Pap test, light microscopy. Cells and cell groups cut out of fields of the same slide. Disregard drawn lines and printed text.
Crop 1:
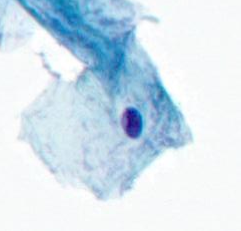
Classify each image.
This shows atypical squamous cells of undetermined significance (ASC-US).
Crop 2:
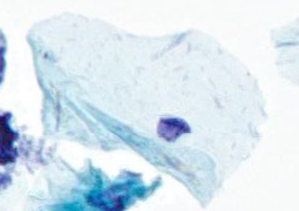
Atypical squamous cells of undetermined significance (ASC-US).
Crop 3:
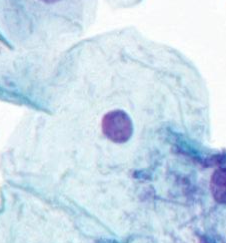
Seen here: atypical squamous cells of undetermined significance (ASC-US) (category: epithelial cell abnormality, squamous).
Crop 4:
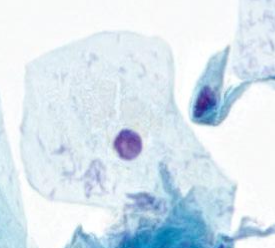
Interpretation: atypical squamous cells of undetermined significance (ASC-US).
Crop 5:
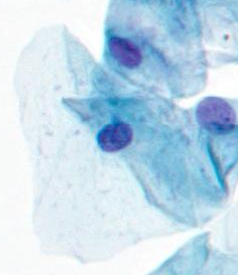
LSIL.
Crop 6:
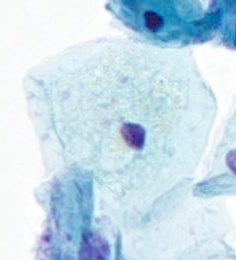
The finding here is atypical squamous cells of undetermined significance (ASC-US).